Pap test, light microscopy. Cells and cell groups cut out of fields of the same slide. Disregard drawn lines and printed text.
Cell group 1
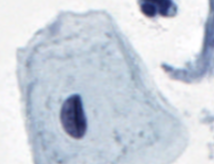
{"finding": "intermediate squamous cell(s)", "category": "normal cellular component"}
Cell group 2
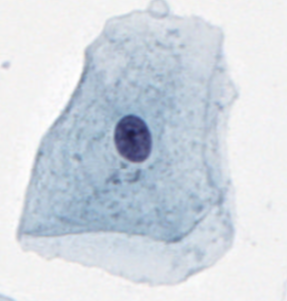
{"finding": "intermediate squamous cell(s)", "category": "normal cellular component"}